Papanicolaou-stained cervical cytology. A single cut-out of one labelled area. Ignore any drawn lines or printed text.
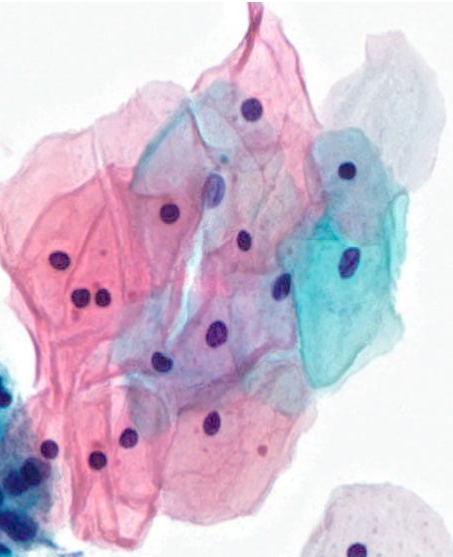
Interpretation: superficial squamous cell(s).